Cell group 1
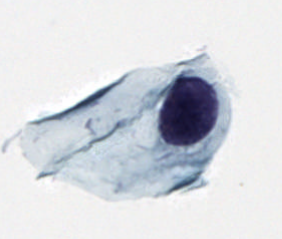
Papanicolaou-stained cervical cytology.
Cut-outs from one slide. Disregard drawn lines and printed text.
The finding here is low-grade squamous intraepithelial lesion (LSIL).
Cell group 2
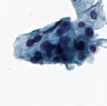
The finding here is intermediate squamous cell(s).
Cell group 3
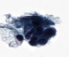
ASC-H.
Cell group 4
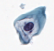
The finding here is low-grade squamous intraepithelial lesion (LSIL).